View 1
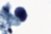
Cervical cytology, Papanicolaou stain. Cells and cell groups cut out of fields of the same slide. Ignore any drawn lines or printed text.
The finding here is atypical squamous cells, cannot exclude HSIL (ASC-H).
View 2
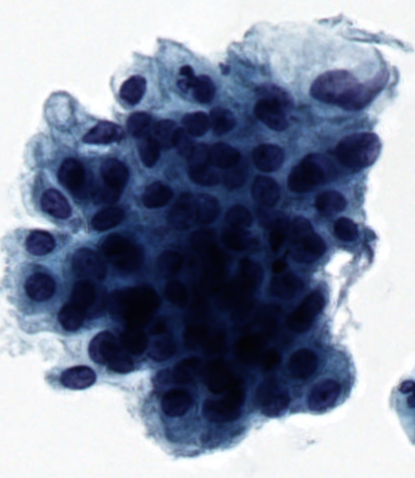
Read as HSIL.
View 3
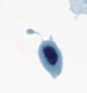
The finding here is atypical squamous cells, cannot exclude HSIL (ASC-H).